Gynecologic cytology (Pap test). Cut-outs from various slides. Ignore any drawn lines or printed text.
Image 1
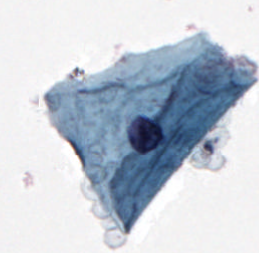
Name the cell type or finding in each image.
Intermediate squamous cell(s). Category: normal cellular component.
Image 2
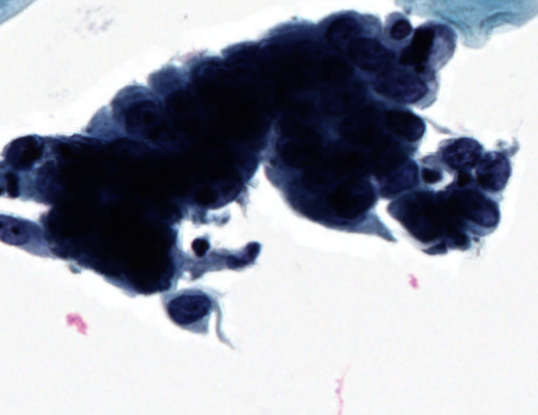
Seen here: atypical glandular cells, favor neoplastic (AGC-FN) (category: epithelial cell abnormality, glandular).
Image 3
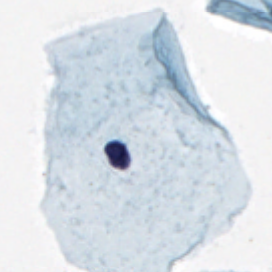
Seen here: superficial squamous cell(s) (category: normal cellular component).
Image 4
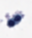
Atypical squamous cells, cannot exclude HSIL (ASC-H).
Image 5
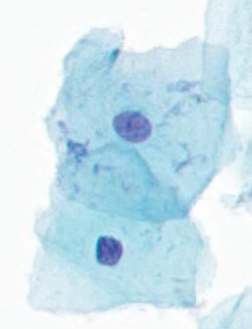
This shows intermediate squamous cell(s).
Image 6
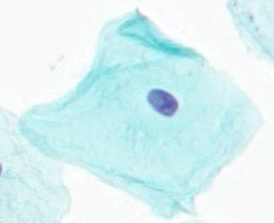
Interpretation: intermediate squamous cell(s).
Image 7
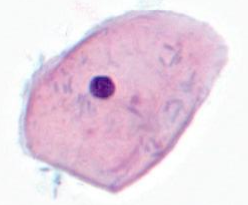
This shows superficial squamous cell(s).
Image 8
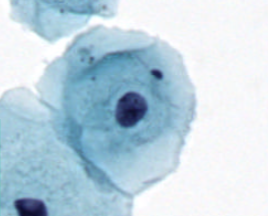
This shows intermediate squamous cell(s).